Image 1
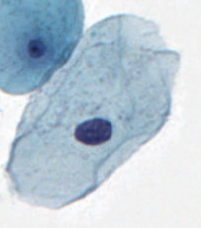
Papanicolaou-stained cervical cytology.
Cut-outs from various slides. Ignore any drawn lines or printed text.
Read as intermediate squamous cell(s).
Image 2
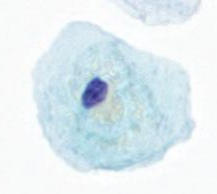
Seen here: intermediate squamous cell(s) (category: normal cellular component).
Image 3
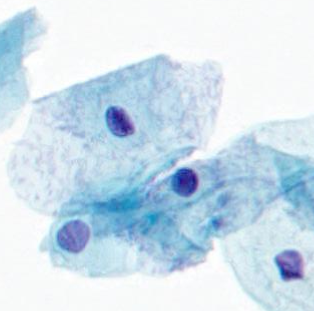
Atypical squamous cells of undetermined significance (ASC-US). Category: epithelial cell abnormality, squamous.
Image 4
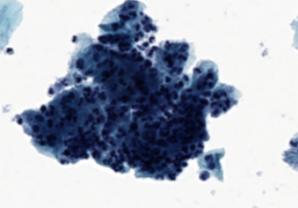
This shows polymorphonuclear neutrophil(s).